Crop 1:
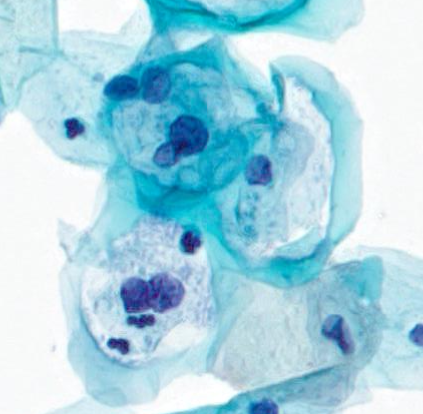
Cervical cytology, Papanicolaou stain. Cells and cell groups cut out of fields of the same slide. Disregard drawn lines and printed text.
This shows LSIL.
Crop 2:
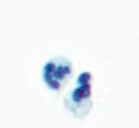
This shows polymorphonuclear neutrophil(s).
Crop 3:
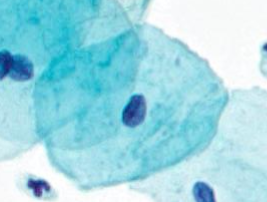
Intermediate squamous cell(s).